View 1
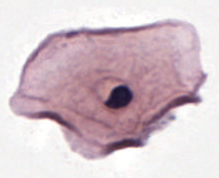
Gynecologic cytology (Pap test).
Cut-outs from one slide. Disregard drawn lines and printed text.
Read as superficial squamous cell(s).
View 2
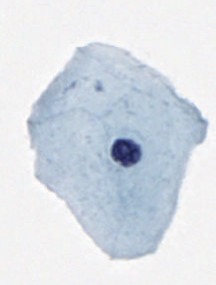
Interpretation: intermediate squamous cell(s).
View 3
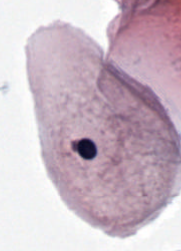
This shows superficial squamous cell(s).
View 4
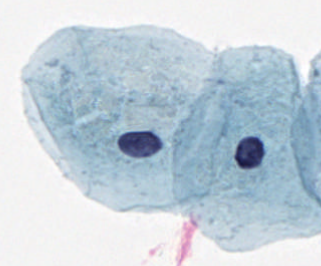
Read as intermediate squamous cell(s).
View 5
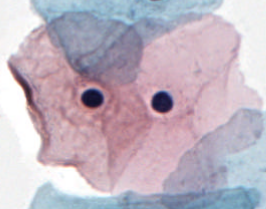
Superficial squamous cell(s).
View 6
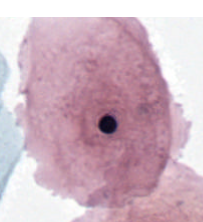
Superficial squamous cell(s). Category: normal cellular component.
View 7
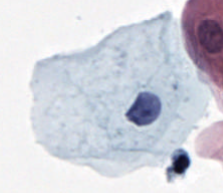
Read as intermediate squamous cell(s).
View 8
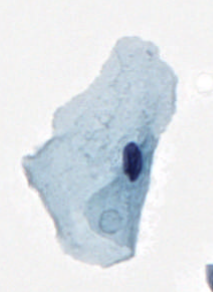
This shows intermediate squamous cell(s).